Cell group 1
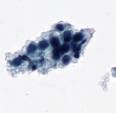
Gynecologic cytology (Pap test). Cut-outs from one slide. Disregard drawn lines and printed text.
This shows ASC-H.
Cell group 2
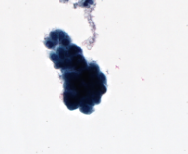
This shows parabasal cell(s).
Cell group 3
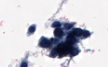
Interpretation: HSIL.